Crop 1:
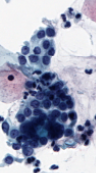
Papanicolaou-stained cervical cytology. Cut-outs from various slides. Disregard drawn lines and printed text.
Interpretation: endocervical cell(s).
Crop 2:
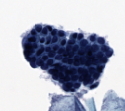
The finding here is endocervical cell(s).
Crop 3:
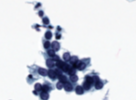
HSIL. Category: epithelial cell abnormality, squamous.
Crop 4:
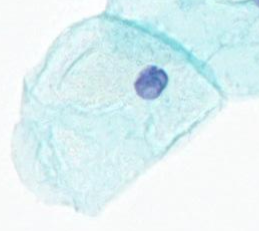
Seen here: intermediate squamous cell(s) (category: normal cellular component).
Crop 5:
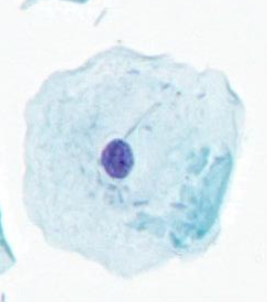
Seen here: superficial squamous cell(s) (category: normal cellular component).
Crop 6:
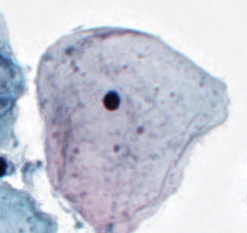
Interpretation: superficial squamous cell(s).